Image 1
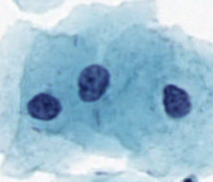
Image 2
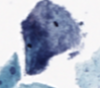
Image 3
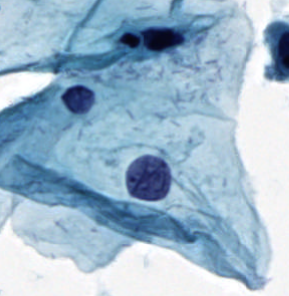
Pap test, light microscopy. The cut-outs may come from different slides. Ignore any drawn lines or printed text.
Image 1: intermediate squamous cell(s)
Image 2: shift in flora suggestive of bacterial vaginosis
Image 3: squamous cell(s) with repair